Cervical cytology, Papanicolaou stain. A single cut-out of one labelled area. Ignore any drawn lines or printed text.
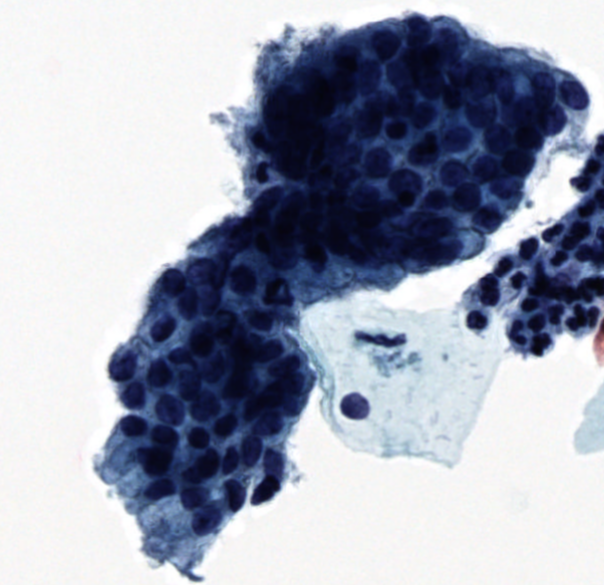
Seen here: endocervical cell(s) (category: normal cellular component).